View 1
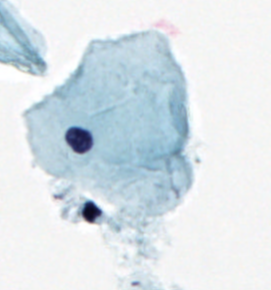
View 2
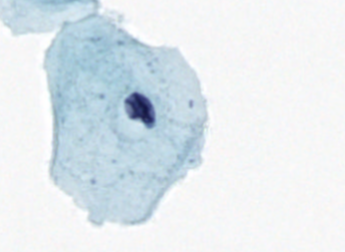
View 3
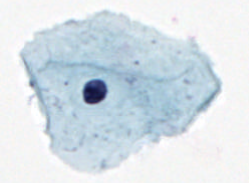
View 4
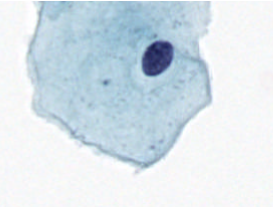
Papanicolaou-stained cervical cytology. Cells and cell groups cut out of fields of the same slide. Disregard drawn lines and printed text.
View 1: intermediate squamous cell(s)
View 2: superficial squamous cell(s)
View 3: superficial squamous cell(s)
View 4: intermediate squamous cell(s)